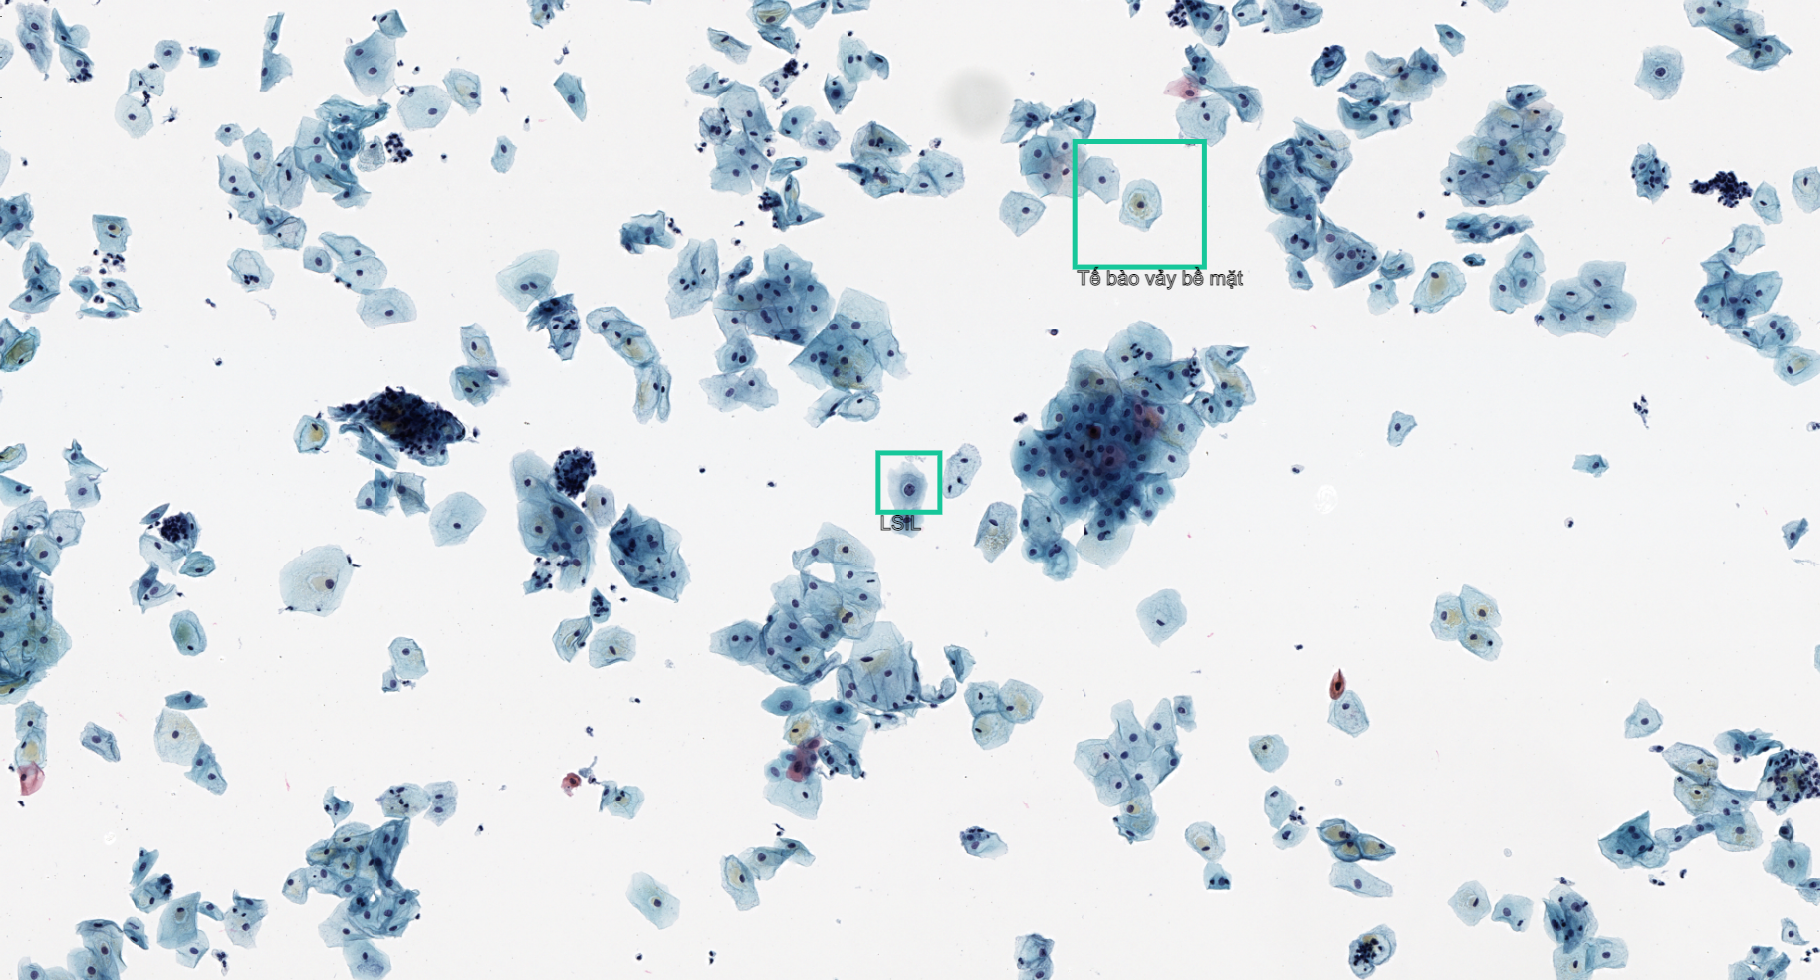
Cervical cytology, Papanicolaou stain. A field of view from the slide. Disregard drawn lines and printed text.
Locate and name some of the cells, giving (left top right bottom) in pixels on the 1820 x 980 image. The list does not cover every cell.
1. Superficial squamous cell(s): (589 301 692 441)
2. Superficial squamous cell(s): (1075 142 1204 267)